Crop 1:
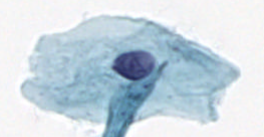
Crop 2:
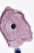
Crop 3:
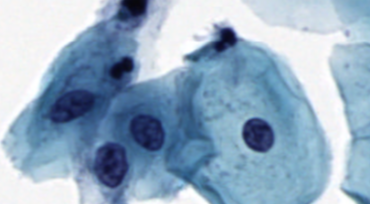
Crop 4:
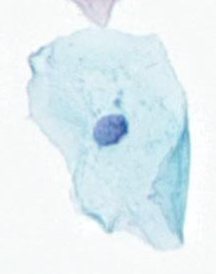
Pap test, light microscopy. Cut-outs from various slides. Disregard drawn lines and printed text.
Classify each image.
Crop 1: intermediate squamous cell(s)
Crop 2: superficial squamous cell(s)
Crop 3: intermediate squamous cell(s)
Crop 4: intermediate squamous cell(s)